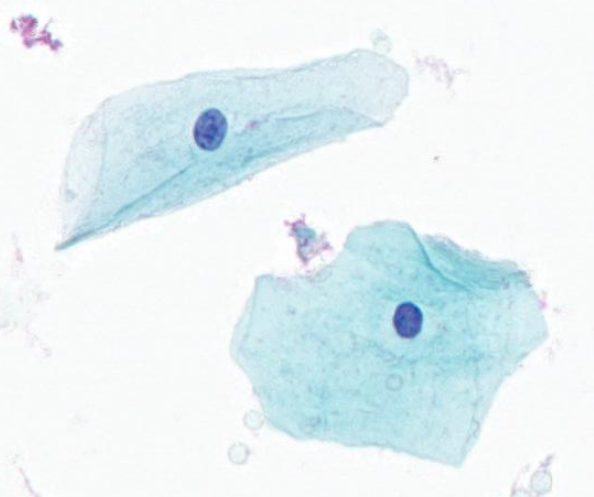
Pap test, light microscopy.
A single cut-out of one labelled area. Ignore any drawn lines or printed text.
{"finding": "intermediate squamous cell(s)", "category": "normal cellular component"}